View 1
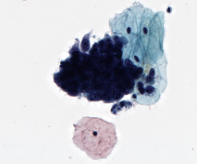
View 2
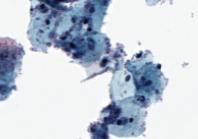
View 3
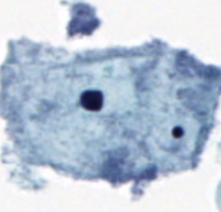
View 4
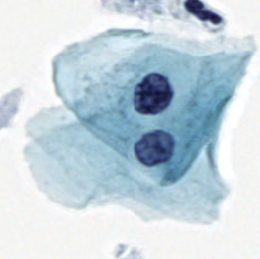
Papanicolaou-stained cervical cytology.
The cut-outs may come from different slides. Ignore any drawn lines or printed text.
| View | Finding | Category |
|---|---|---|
| 1 | atypical glandular cells, favor neoplastic | epithelial cell abnormality, glandular |
| 2 | Gardnerella vaginalis | organism |
| 3 | superficial squamous cell(s) | normal cellular component |
| 4 | ASC-US | epithelial cell abnormality, squamous |